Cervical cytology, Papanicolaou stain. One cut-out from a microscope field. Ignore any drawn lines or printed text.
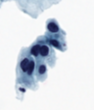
Atypical squamous cells, cannot exclude HSIL (ASC-H). Category: epithelial cell abnormality, squamous.